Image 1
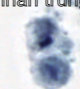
Gynecologic cytology (Pap test).
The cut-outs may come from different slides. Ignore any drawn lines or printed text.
{"finding": "neutrophil(s)"}
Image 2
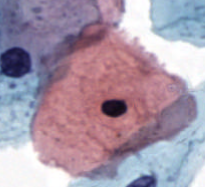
{"finding": "superficial squamous cell(s)", "category": "normal cellular component"}
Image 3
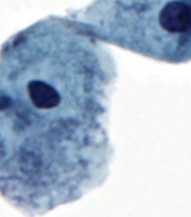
{"finding": "Gardnerella vaginalis", "category": "organism"}
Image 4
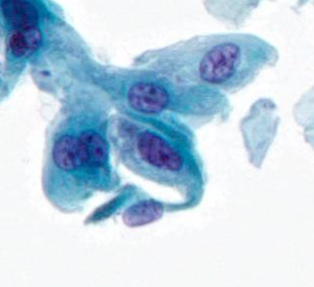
{"finding": "squamous metaplasia", "category": "non-neoplastic finding"}